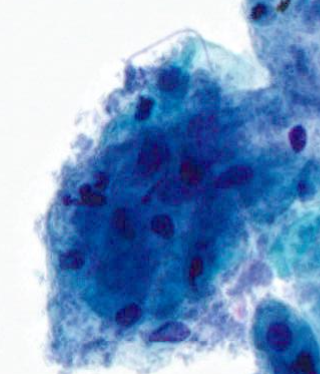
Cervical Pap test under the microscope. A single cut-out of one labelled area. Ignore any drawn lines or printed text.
{"finding": "Gardnerella vaginalis", "category": "organism"}